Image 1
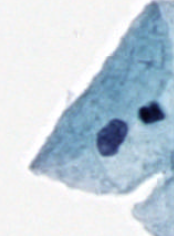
Gynecologic cytology (Pap test).
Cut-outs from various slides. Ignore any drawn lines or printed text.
Seen here: intermediate squamous cell(s) (category: normal cellular component).
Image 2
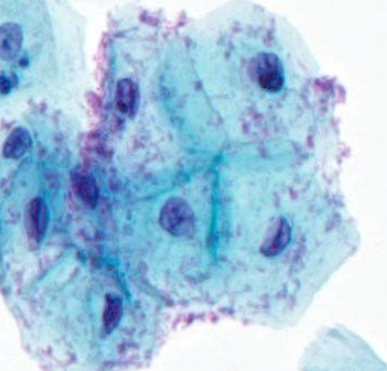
This shows shift in flora suggestive of bacterial vaginosis.
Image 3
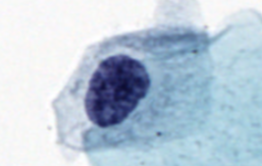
ASC-H.
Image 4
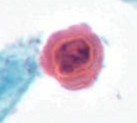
Cell(s) infected with herpes simplex virus (HSV). Category: organism.
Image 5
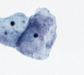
The finding here is shift in flora suggestive of bacterial vaginosis.